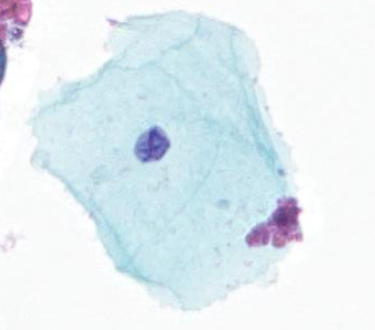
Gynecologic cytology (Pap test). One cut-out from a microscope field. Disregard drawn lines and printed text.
Interpretation: intermediate squamous cell(s).